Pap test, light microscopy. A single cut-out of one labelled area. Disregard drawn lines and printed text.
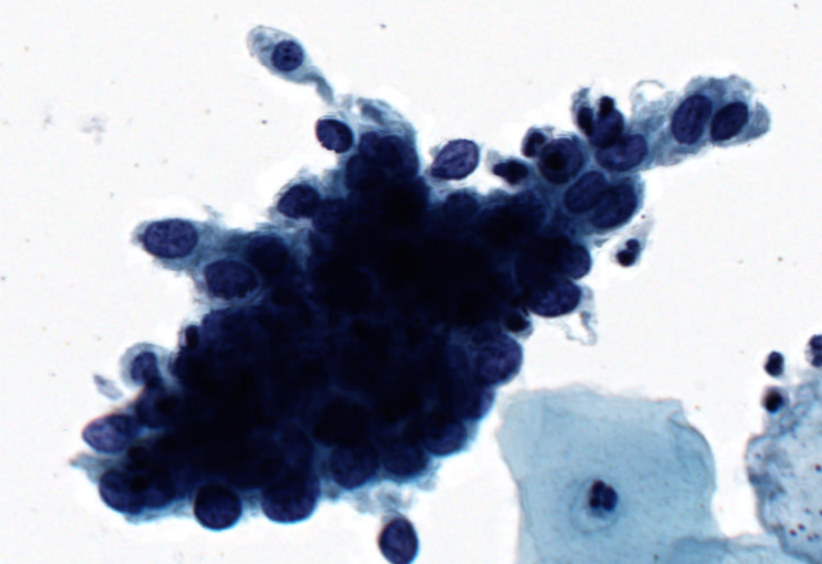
Finding: endocervical adenocarcinoma
Category: epithelial cell abnormality, glandular